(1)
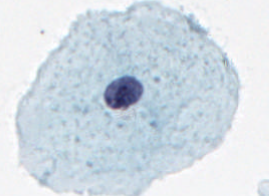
Gynecologic cytology (Pap test).
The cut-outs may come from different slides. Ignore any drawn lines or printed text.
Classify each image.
Read as intermediate squamous cell(s).
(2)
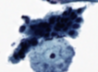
The finding here is endocervical glandular cell(s).
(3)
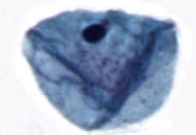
Seen here: superficial squamous cell(s) (category: normal cellular component).
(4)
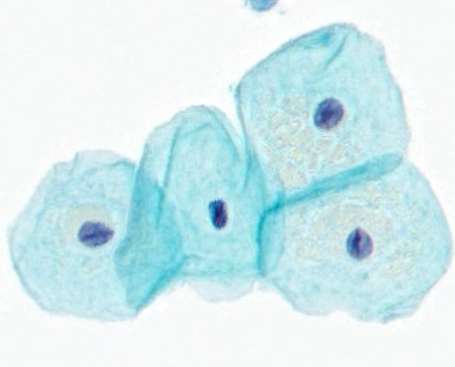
Intermediate squamous cell(s).
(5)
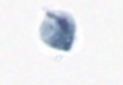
This shows Trichomonas vaginalis.